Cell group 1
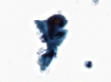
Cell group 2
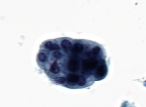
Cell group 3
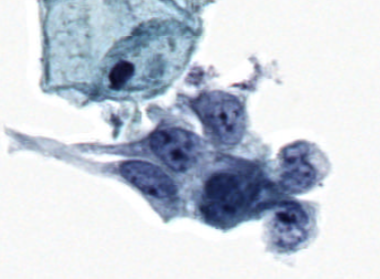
Gynecologic cytology (Pap test).
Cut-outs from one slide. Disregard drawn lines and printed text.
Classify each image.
Cell group 1: squamous metaplasia
Cell group 2: atypical glandular cells, favor neoplastic (AGC-FN)
Cell group 3: atypical glandular cells, favor neoplastic (AGC-FN)